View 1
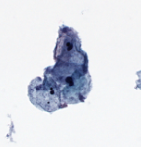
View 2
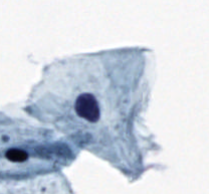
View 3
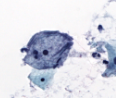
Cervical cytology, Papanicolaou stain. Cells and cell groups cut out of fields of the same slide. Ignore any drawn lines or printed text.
View 1: shift in flora suggestive of bacterial vaginosis
View 2: intermediate squamous cell(s)
View 3: shift in flora suggestive of bacterial vaginosis